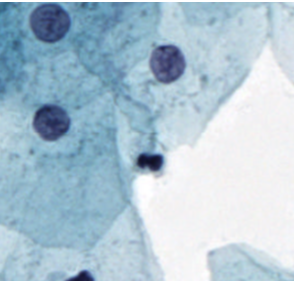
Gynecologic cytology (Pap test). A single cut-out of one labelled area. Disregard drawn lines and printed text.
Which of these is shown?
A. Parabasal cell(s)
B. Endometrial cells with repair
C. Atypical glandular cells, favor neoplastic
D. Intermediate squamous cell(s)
D. Intermediate squamous cell(s)